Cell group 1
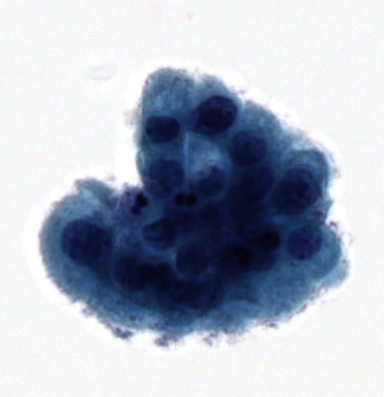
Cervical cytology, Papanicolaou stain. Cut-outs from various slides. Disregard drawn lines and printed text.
This shows endocervical cells with repair.
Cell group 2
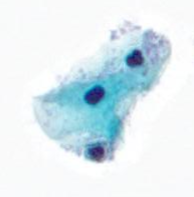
This shows superficial squamous cell(s).
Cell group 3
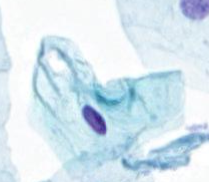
Read as atypical squamous cells of undetermined significance (ASC-US).
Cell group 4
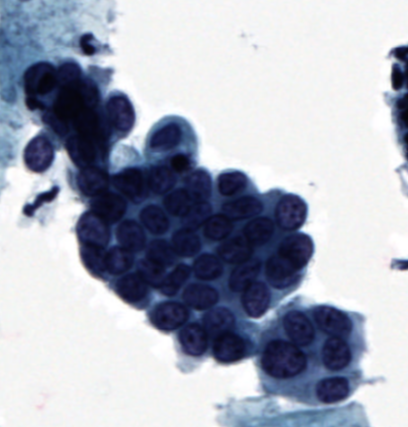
This shows endocervical cell(s).
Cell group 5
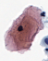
This shows superficial squamous cell(s).